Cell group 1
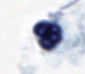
Cervical cytology, Papanicolaou stain.
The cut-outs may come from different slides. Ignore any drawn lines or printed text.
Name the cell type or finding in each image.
Read as neutrophil(s).
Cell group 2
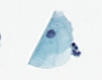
Seen here: intermediate squamous cell(s) (category: normal cellular component).
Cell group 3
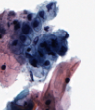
Read as endocervical glandular cell(s).
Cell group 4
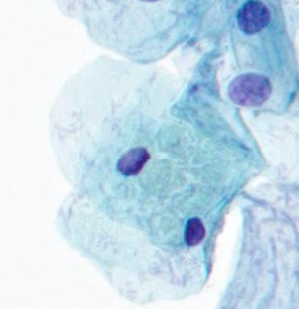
Interpretation: atypical squamous cells of undetermined significance (ASC-US).